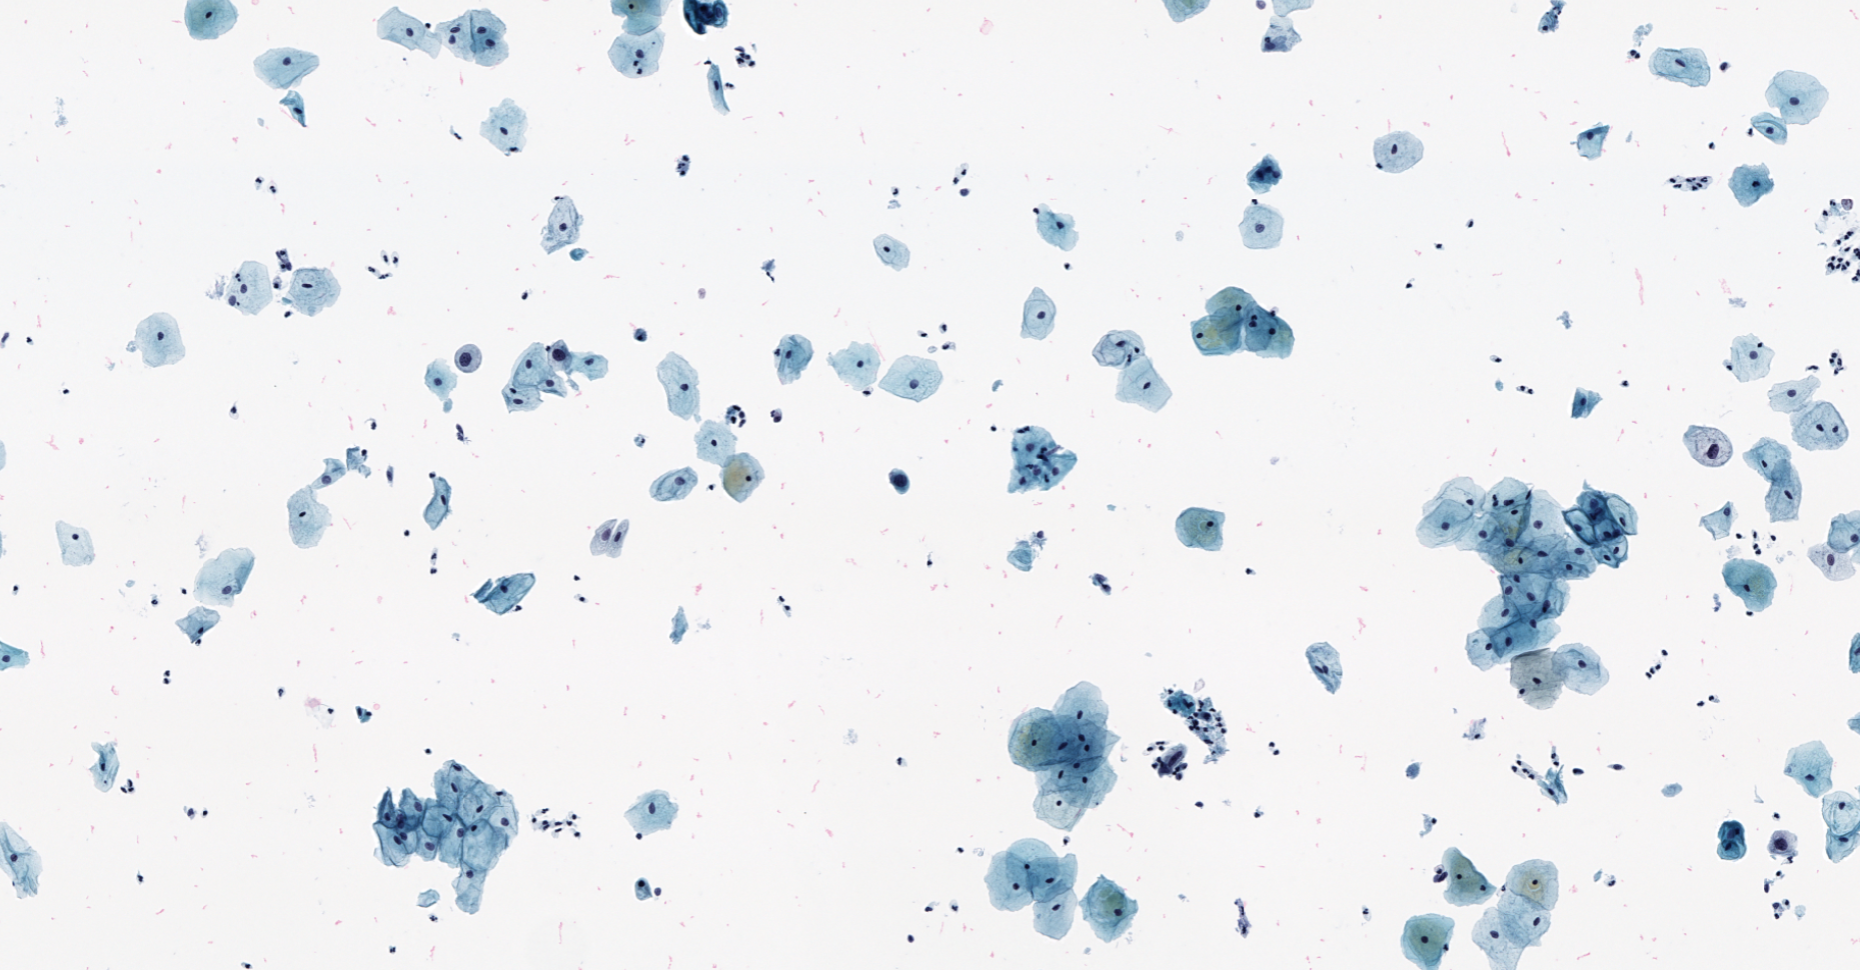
Papanicolaou-stained cervical cytology.
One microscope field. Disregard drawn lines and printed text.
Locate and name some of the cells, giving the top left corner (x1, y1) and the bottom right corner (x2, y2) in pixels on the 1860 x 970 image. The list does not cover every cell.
Atypical squamous cells, cannot exclude HSIL (ASC-H) at x1=444, y1=337, x2=489, y2=378
Atypical squamous cells, cannot exclude HSIL (ASC-H) at x1=535, y1=336, x2=613, y2=383
Pregnancy-associated change at x1=703, y1=448, x2=783, y2=523
Atypical squamous cells, cannot exclude HSIL (ASC-H) at x1=861, y1=436, x2=955, y2=536
Atypical squamous cells, cannot exclude HSIL (ASC-H) at x1=1749, y1=821, x2=1798, y2=873